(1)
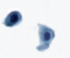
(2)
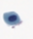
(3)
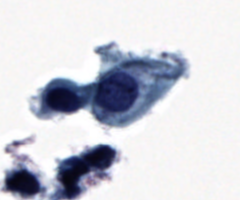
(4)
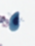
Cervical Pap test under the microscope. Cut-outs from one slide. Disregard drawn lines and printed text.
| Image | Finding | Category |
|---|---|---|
| 1 | squamous metaplasia | non-neoplastic finding |
| 2 | squamous metaplasia | non-neoplastic finding |
| 3 | squamous metaplasia | non-neoplastic finding |
| 4 | squamous metaplasia | non-neoplastic finding |